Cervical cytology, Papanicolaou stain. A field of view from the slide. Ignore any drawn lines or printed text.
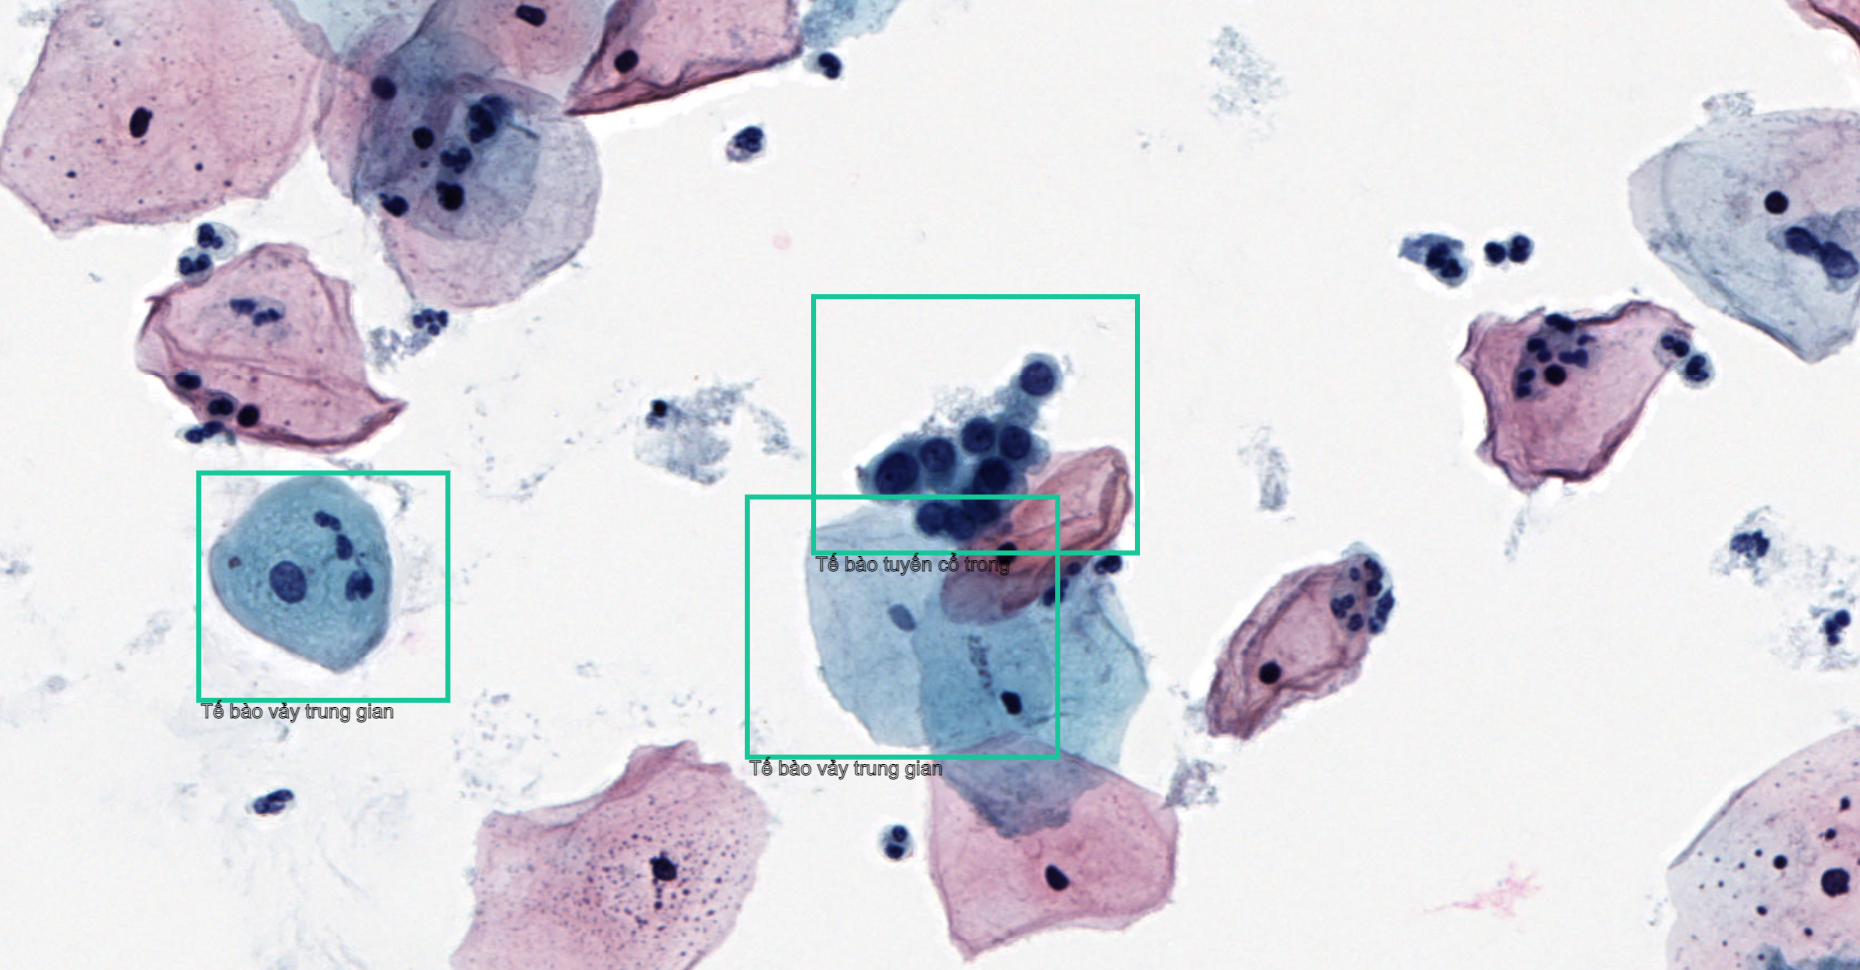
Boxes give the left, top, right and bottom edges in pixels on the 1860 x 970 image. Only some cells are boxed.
Superficial squamous cell(s) at left=0, top=0, right=461, bottom=451
Intermediate squamous cell(s) at left=199, top=473, right=448, bottom=700
Superficial squamous cell(s) at left=400, top=731, right=780, bottom=970
Squamous metaplasia at left=814, top=297, right=1137, bottom=553